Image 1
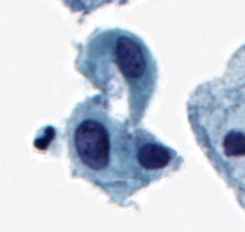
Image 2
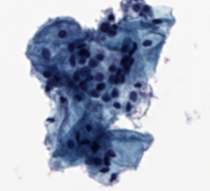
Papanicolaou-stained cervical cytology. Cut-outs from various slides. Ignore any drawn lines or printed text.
Image 1: squamous metaplasia
Image 2: Gardnerella vaginalis (shift in flora suggestive of bacterial vaginosis)